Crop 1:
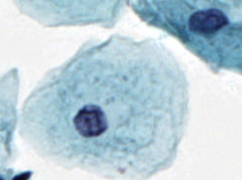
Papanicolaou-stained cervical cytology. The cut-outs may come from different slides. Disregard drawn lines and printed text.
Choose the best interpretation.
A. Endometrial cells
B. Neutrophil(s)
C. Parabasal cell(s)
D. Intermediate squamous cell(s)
D. Intermediate squamous cell(s)
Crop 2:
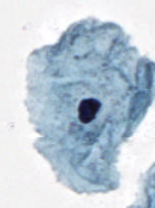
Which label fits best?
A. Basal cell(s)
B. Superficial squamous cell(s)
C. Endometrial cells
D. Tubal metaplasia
B. Superficial squamous cell(s)
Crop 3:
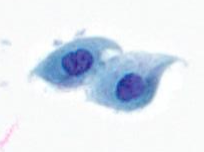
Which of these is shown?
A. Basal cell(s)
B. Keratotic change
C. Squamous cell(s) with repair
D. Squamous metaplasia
D. Squamous metaplasia